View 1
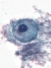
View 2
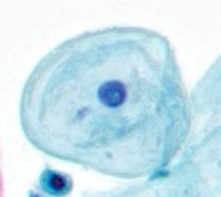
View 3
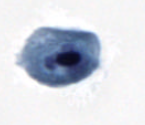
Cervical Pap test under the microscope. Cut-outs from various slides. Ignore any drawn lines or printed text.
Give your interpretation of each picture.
View 1: squamous metaplasia
View 2: intermediate squamous cell(s)
View 3: parabasal cell(s)